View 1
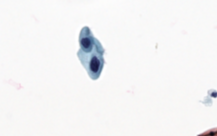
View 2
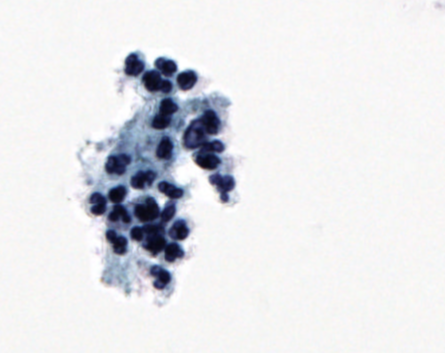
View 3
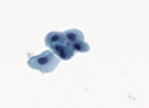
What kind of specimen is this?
Gynecologic cytology (Pap test).
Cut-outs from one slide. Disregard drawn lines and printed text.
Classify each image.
View 1: low-grade squamous intraepithelial lesion (LSIL)
View 2: neutrophil(s)
View 3: ASC-H